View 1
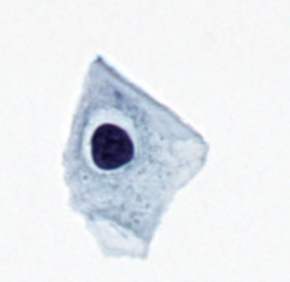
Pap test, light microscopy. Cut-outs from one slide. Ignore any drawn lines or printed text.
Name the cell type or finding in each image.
Seen here: ASC-US (category: epithelial cell abnormality, squamous).
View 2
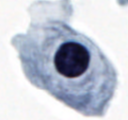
The finding here is ASC-US.
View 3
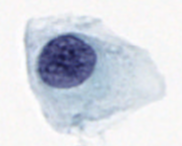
LSIL.
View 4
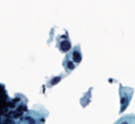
Read as atypical squamous cells, cannot exclude HSIL (ASC-H).